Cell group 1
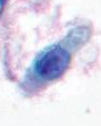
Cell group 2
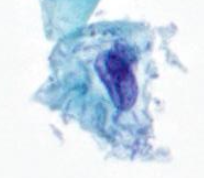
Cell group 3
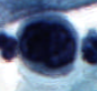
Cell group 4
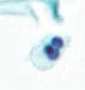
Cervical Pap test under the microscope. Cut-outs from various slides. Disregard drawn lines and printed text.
Cell group 1: endocervical glandular cell(s)
Cell group 2: squamous metaplasia
Cell group 3: atypical squamous cells, cannot exclude HSIL (ASC-H)
Cell group 4: neutrophil(s)